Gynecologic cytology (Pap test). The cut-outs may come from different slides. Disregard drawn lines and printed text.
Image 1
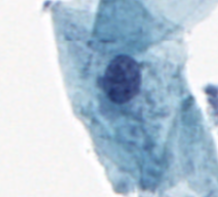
Read as intermediate squamous cell(s).
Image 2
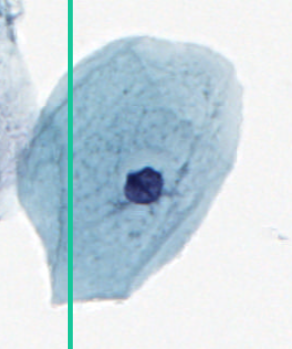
Seen here: intermediate squamous cell(s) (category: normal cellular component).
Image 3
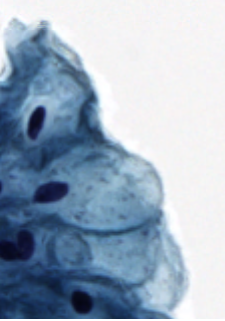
The finding here is intermediate squamous cell(s).